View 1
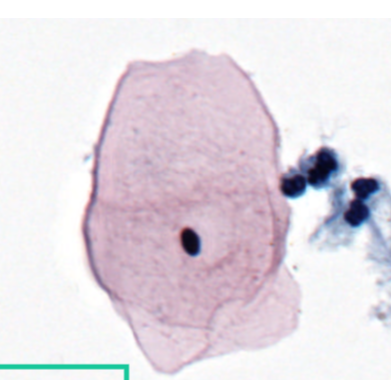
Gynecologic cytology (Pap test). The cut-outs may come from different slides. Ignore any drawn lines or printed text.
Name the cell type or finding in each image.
The finding here is superficial squamous cell(s).
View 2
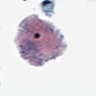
Superficial squamous cell(s).
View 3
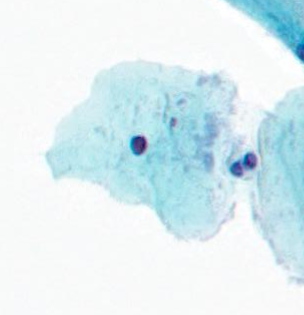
Superficial squamous cell(s).
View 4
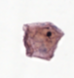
Seen here: superficial squamous cell(s) (category: normal cellular component).
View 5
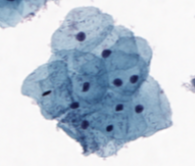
Read as intermediate squamous cell(s).
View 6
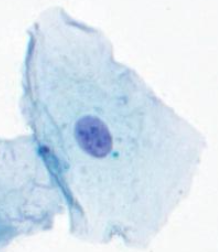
Seen here: intermediate squamous cell(s) (category: normal cellular component).